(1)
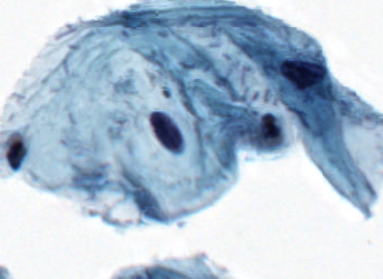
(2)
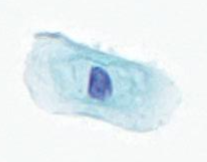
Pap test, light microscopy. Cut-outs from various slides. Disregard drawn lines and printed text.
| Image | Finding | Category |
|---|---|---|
| 1 | superficial squamous cell(s) | normal cellular component |
| 2 | intermediate squamous cell(s) | normal cellular component |